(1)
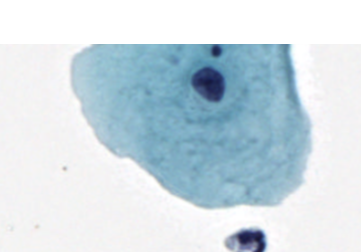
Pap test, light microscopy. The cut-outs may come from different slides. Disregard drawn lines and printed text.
Finding: intermediate squamous cell(s)
Category: normal cellular component
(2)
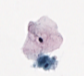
Finding: superficial squamous cell(s)
Category: normal cellular component
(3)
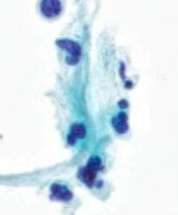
Finding: polymorphonuclear neutrophil(s)
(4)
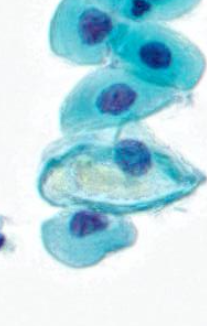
Finding: ASC-H
Category: epithelial cell abnormality, squamous
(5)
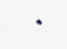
Finding: polymorphonuclear neutrophil(s)
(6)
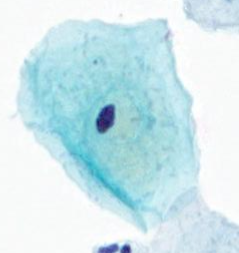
Finding: superficial squamous cell(s)
Category: normal cellular component